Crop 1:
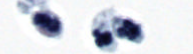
Gynecologic cytology (Pap test).
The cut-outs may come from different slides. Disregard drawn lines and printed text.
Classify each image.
Read as neutrophil(s).
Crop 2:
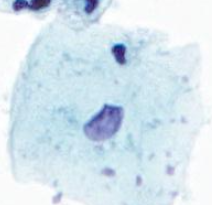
Interpretation: superficial squamous cell(s).